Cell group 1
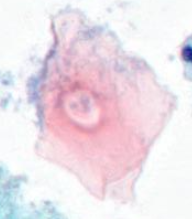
Cervical Pap test under the microscope.
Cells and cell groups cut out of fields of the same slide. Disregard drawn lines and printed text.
{"finding": "superficial squamous cell(s)", "category": "normal cellular component"}
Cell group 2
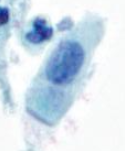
{"finding": "tubal metaplasia", "category": "non-neoplastic finding"}